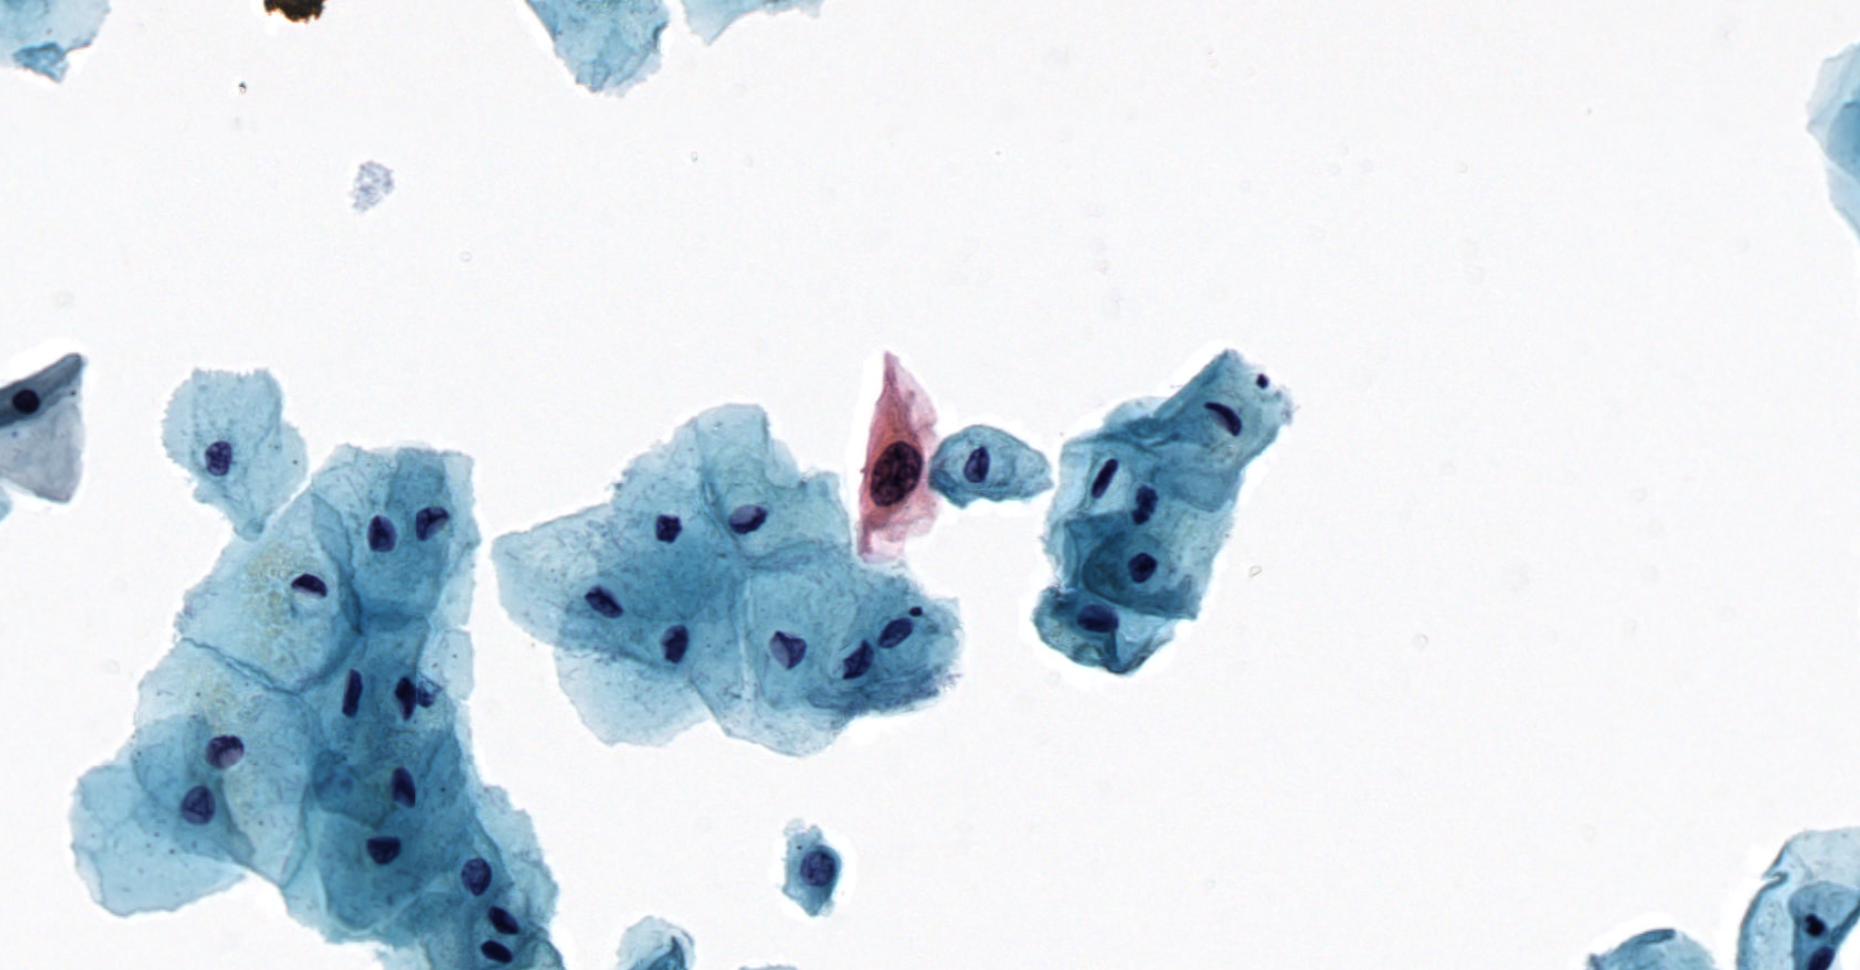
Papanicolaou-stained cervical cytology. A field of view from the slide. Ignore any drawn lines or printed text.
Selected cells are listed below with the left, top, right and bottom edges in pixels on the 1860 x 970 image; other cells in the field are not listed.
1. Intermediate squamous cell(s): left=35, top=641, right=360, bottom=970
2. Intermediate squamous cell(s): left=103, top=327, right=332, bottom=547
3. Intermediate squamous cell(s): left=474, top=445, right=767, bottom=737
4. Low-grade squamous intraepithelial lesion (LSIL): left=806, top=333, right=996, bottom=611